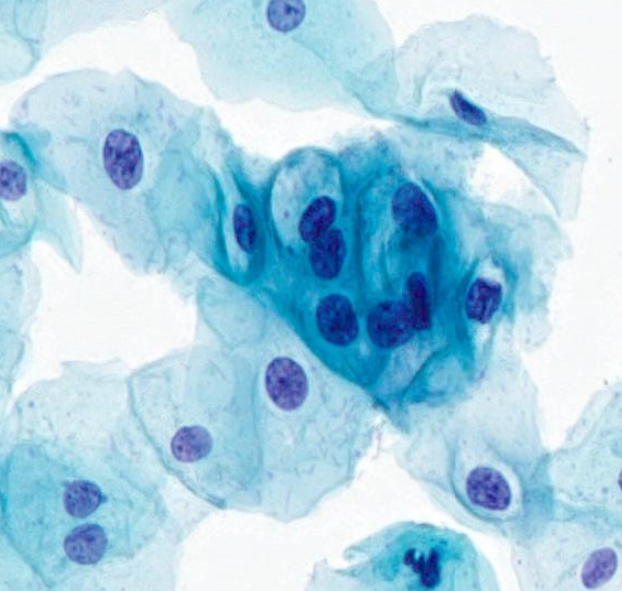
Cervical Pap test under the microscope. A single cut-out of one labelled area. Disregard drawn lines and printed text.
Atypical squamous cells of undetermined significance (ASC-US).